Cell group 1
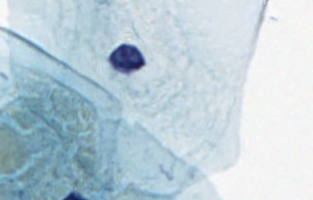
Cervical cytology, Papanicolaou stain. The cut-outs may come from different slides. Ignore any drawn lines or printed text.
This shows intermediate squamous cell(s).
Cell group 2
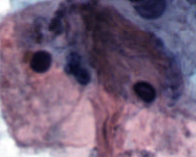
The finding here is superficial squamous cell(s).
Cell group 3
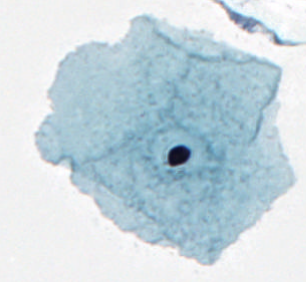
The finding here is superficial squamous cell(s).
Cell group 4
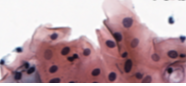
Superficial squamous cell(s). Category: normal cellular component.
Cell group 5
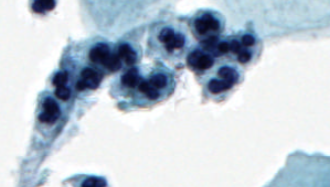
Interpretation: neutrophil(s).